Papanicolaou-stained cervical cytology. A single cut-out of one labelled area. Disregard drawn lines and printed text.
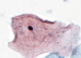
Seen here: superficial squamous cell(s) (category: normal cellular component).